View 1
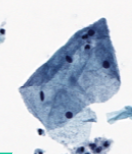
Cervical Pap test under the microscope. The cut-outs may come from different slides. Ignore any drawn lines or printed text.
The finding here is Gardnerella vaginalis (shift in flora suggestive of bacterial vaginosis).
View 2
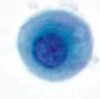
Squamous metaplasia. Category: non-neoplastic finding.